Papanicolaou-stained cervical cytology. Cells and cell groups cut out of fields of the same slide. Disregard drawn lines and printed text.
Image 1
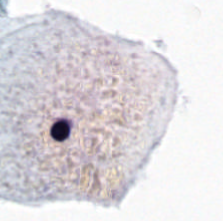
Superficial squamous cell(s). Category: normal cellular component.
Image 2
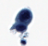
HSIL. Category: epithelial cell abnormality, squamous.
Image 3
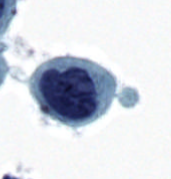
HSIL. Category: epithelial cell abnormality, squamous.